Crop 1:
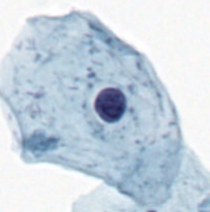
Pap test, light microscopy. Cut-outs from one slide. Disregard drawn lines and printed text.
Intermediate squamous cell(s). Category: normal cellular component.
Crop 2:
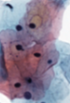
Interpretation: superficial squamous cell(s).
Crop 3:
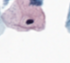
Interpretation: superficial squamous cell(s).
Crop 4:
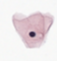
Superficial squamous cell(s).
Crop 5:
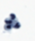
The finding here is neutrophil(s).
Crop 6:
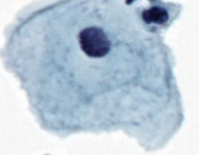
Read as intermediate squamous cell(s).
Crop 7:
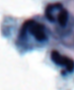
Read as neutrophil(s).
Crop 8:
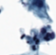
This shows neutrophil(s).